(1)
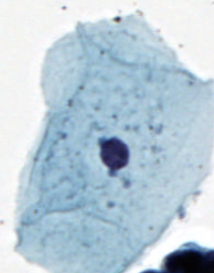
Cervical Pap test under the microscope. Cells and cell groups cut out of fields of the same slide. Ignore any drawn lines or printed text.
This shows intermediate squamous cell(s).
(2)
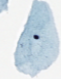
Superficial squamous cell(s). Category: normal cellular component.
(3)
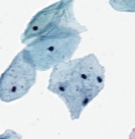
Read as superficial squamous cell(s).
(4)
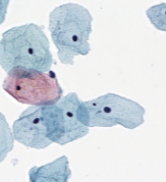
Superficial squamous cell(s). Category: normal cellular component.